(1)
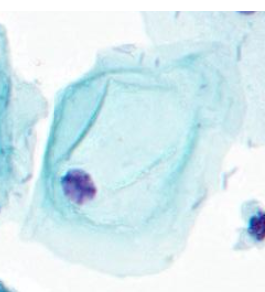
Papanicolaou-stained cervical cytology.
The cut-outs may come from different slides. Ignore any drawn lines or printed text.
Interpretation: superficial squamous cell(s).
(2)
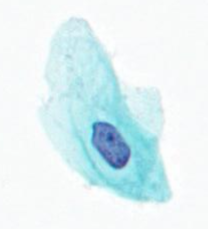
Seen here: atypical squamous cells of undetermined significance (ASC-US) (category: epithelial cell abnormality, squamous).
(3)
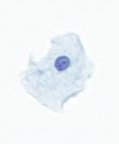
Interpretation: intermediate squamous cell(s).
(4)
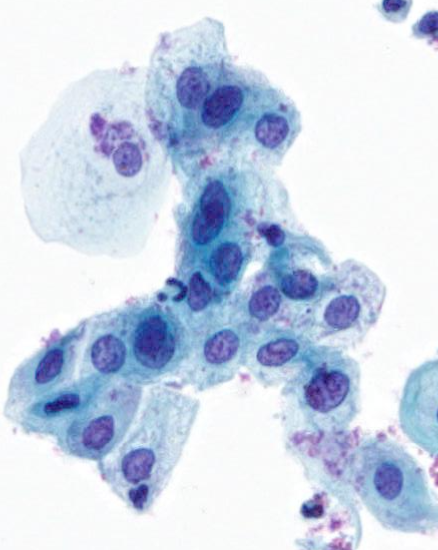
The finding here is atypical squamous cells of undetermined significance (ASC-US).
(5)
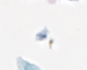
Read as Trichomonas vaginalis.
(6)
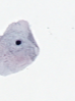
Superficial squamous cell(s). Category: normal cellular component.
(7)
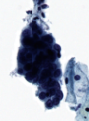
HSIL. Category: epithelial cell abnormality, squamous.
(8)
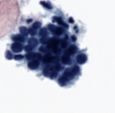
This shows endometrial cells.